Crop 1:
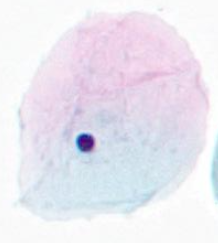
Cervical cytology, Papanicolaou stain.
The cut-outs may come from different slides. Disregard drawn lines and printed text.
{"finding": "superficial squamous cell(s)", "category": "normal cellular component"}
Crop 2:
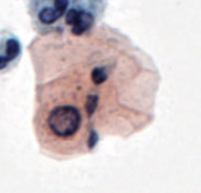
{"finding": "ASC-US", "category": "epithelial cell abnormality, squamous"}
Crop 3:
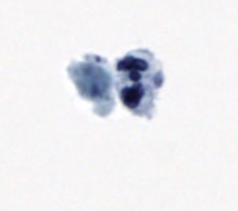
{"finding": "Trichomonas vaginalis", "category": "organism"}